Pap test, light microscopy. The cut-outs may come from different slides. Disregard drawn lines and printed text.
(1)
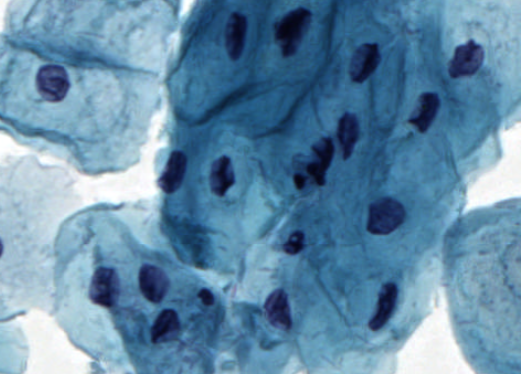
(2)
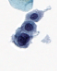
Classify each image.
Image 1: intermediate squamous cell(s)
Image 2: HSIL